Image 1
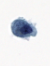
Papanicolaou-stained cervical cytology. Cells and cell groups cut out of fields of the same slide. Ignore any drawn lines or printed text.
{"finding": "squamous metaplasia", "category": "non-neoplastic finding"}
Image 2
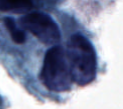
{"finding": "HSIL", "category": "epithelial cell abnormality, squamous"}
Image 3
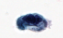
{"finding": "ASC-H", "category": "epithelial cell abnormality, squamous"}
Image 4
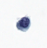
{"finding": "HSIL", "category": "epithelial cell abnormality, squamous"}
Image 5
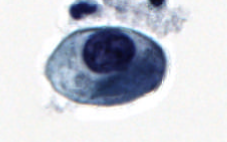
{"finding": "ASC-H", "category": "epithelial cell abnormality, squamous"}